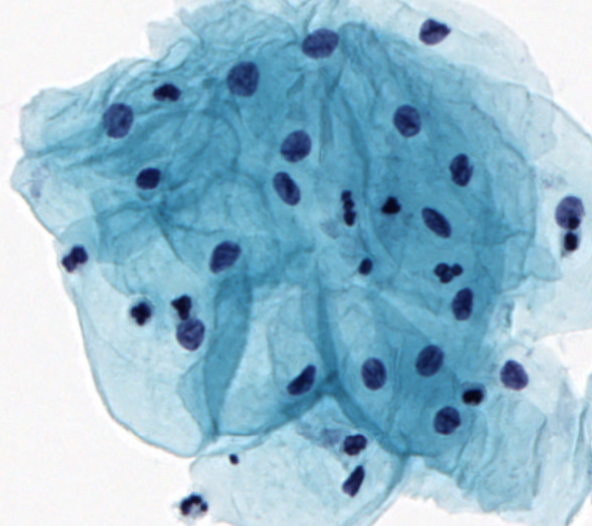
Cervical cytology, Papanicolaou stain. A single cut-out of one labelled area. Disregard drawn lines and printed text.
The finding here is intermediate squamous cell(s).